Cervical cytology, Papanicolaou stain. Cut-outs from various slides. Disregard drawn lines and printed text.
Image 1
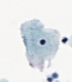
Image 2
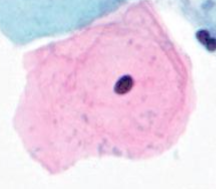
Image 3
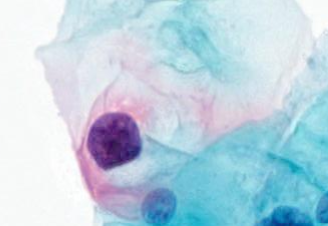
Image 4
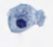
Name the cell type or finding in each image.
Image 1: superficial squamous cell(s)
Image 2: superficial squamous cell(s)
Image 3: LSIL
Image 4: ASC-US